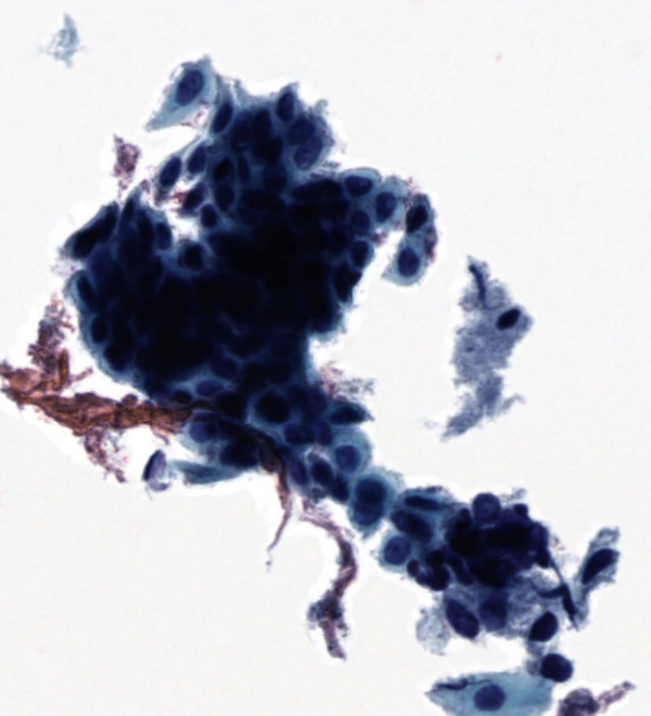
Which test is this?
Papanicolaou-stained cervical cytology.
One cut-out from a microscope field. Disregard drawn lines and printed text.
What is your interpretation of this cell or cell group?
Squamous metaplasia.